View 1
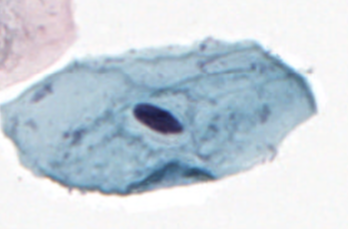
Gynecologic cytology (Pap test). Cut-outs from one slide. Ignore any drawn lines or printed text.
Seen here: superficial squamous cell(s) (category: normal cellular component).
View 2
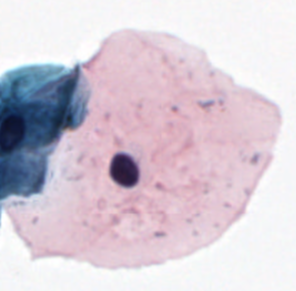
Superficial squamous cell(s).
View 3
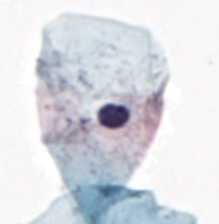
Seen here: superficial squamous cell(s) (category: normal cellular component).
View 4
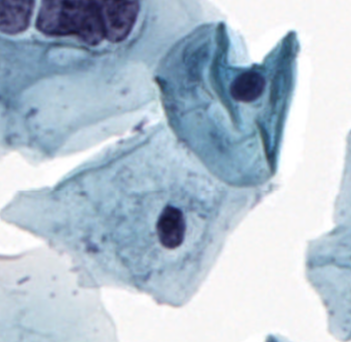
This shows superficial squamous cell(s).
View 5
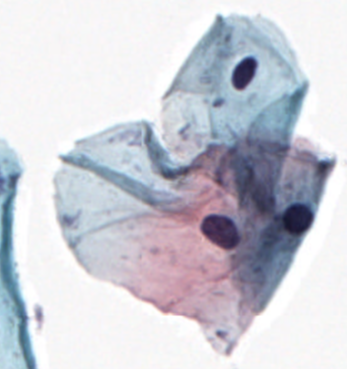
Seen here: superficial squamous cell(s) (category: normal cellular component).
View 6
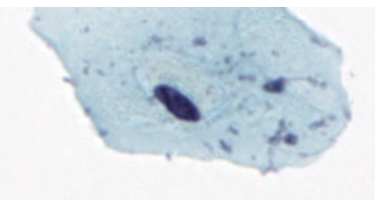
Interpretation: superficial squamous cell(s).